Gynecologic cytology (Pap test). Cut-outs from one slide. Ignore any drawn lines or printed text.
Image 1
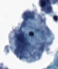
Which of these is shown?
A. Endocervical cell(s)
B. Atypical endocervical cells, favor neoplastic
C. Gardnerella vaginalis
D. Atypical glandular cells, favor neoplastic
C. Gardnerella vaginalis
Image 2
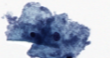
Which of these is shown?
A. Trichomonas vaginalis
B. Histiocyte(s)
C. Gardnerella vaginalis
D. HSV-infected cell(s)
C. Gardnerella vaginalis
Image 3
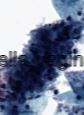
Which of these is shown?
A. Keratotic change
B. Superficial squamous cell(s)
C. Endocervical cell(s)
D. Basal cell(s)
C. Endocervical cell(s)